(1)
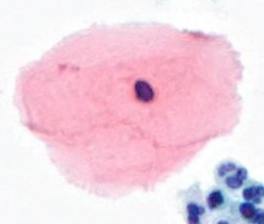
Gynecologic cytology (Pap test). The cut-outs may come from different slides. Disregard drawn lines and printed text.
{"finding": "superficial squamous cell(s)", "category": "normal cellular component"}
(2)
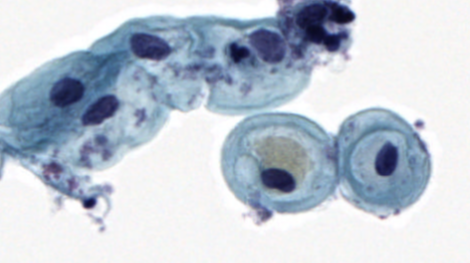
{"finding": "parabasal cell(s)", "category": "normal cellular component"}